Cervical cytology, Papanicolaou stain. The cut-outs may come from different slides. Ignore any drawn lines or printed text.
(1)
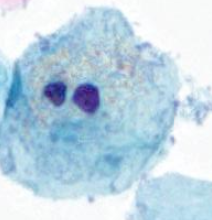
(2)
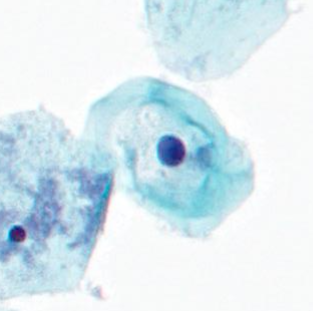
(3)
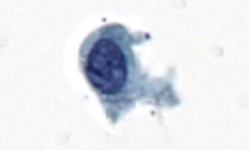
Image 1: Gardnerella vaginalis (shift in flora suggestive of bacterial vaginosis)
Image 2: ASC-US
Image 3: ASC-H